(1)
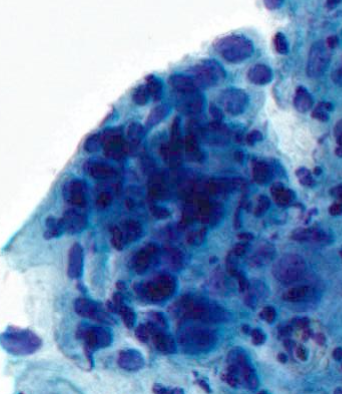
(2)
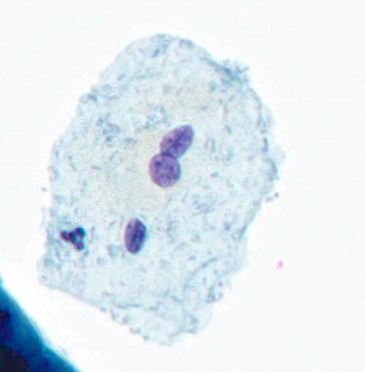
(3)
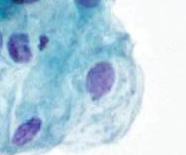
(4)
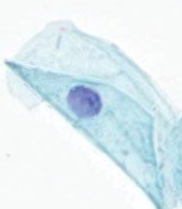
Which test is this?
Gynecologic cytology (Pap test).
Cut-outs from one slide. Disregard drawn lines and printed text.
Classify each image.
Image 1: atypical glandular cells, favor neoplastic (AGC-FN)
Image 2: intermediate squamous cell(s)
Image 3: intermediate squamous cell(s)
Image 4: intermediate squamous cell(s)